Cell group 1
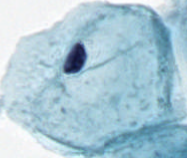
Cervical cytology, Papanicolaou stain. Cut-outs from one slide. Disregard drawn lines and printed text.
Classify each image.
Seen here: intermediate squamous cell(s) (category: normal cellular component).
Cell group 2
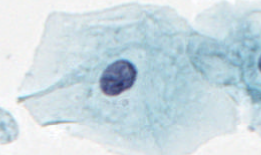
Seen here: intermediate squamous cell(s) (category: normal cellular component).
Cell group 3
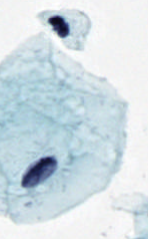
Seen here: intermediate squamous cell(s) (category: normal cellular component).
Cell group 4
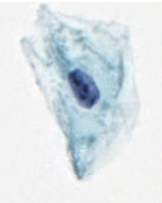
Seen here: intermediate squamous cell(s) (category: normal cellular component).
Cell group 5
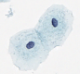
Interpretation: intermediate squamous cell(s).